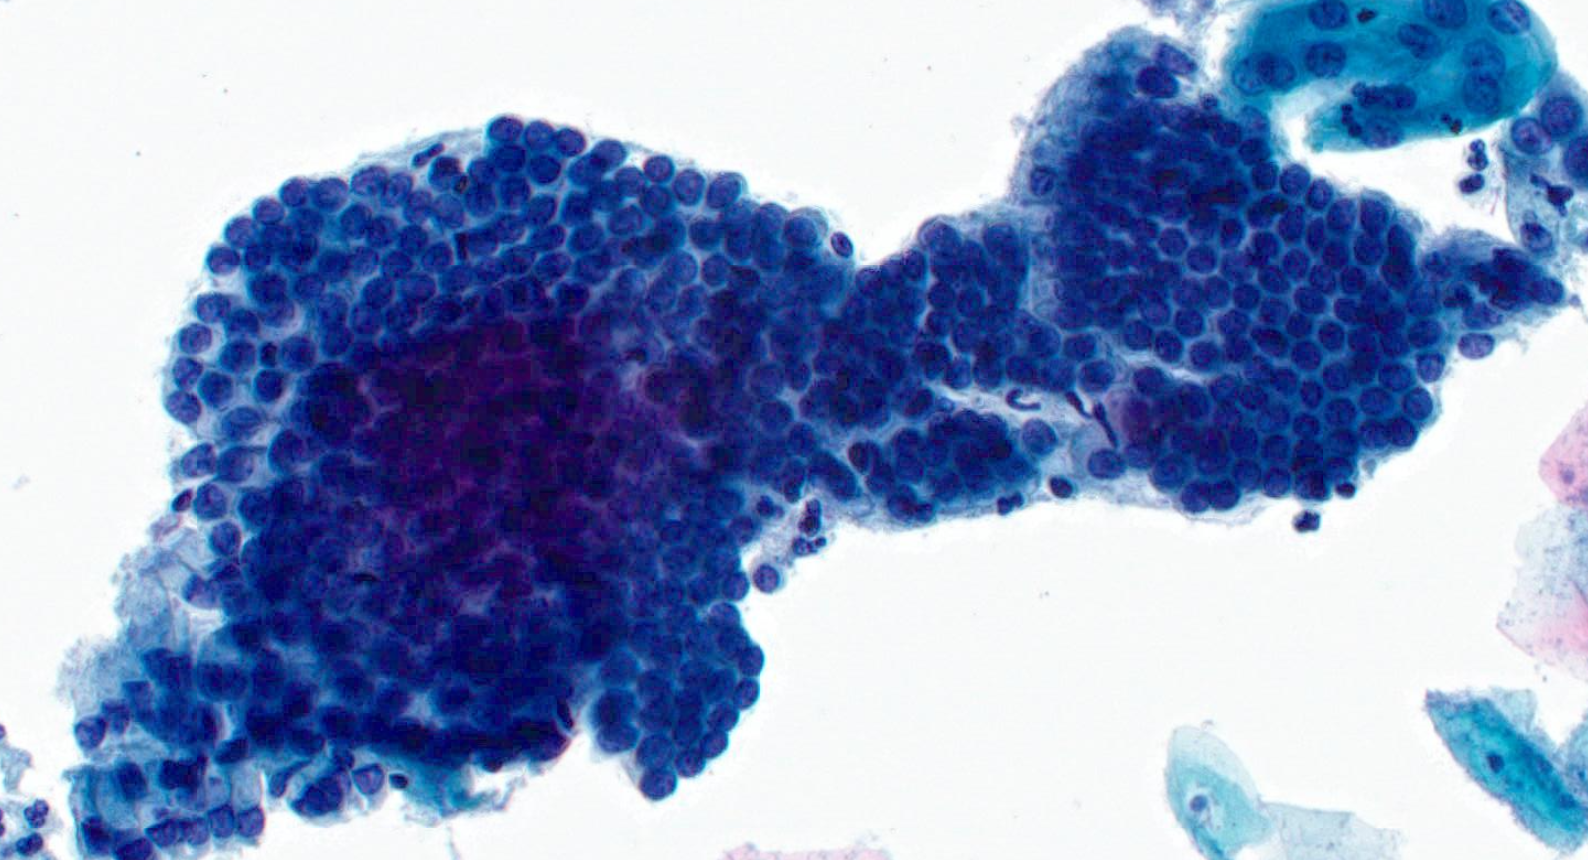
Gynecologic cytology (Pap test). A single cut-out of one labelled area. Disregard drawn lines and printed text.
This shows endocervical cell(s).